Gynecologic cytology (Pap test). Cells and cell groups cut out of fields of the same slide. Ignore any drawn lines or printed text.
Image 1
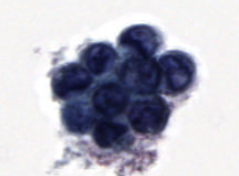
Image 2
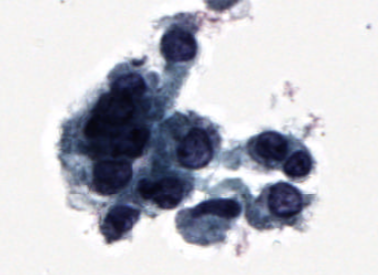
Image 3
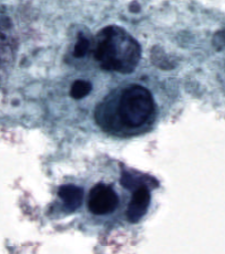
Image 1: endometrial adenocarcinoma
Image 2: adenocarcinoma, not otherwise specified
Image 3: adenocarcinoma, not otherwise specified